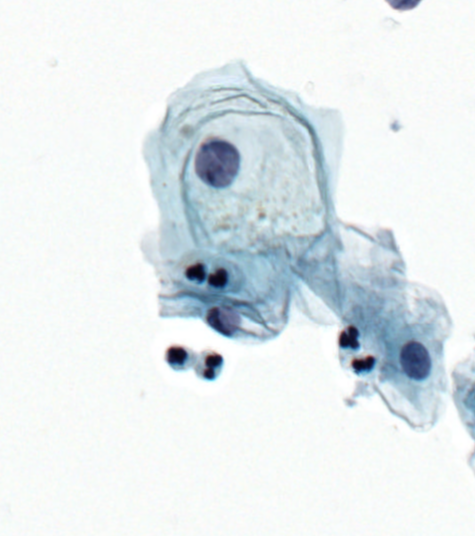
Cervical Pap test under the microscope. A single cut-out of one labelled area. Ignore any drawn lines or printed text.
Seen here: intermediate squamous cell(s) (category: normal cellular component).